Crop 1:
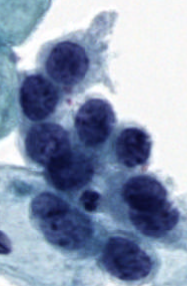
Gynecologic cytology (Pap test).
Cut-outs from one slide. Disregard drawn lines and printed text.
The finding here is high-grade squamous intraepithelial lesion (HSIL).
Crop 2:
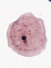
The finding here is superficial squamous cell(s).